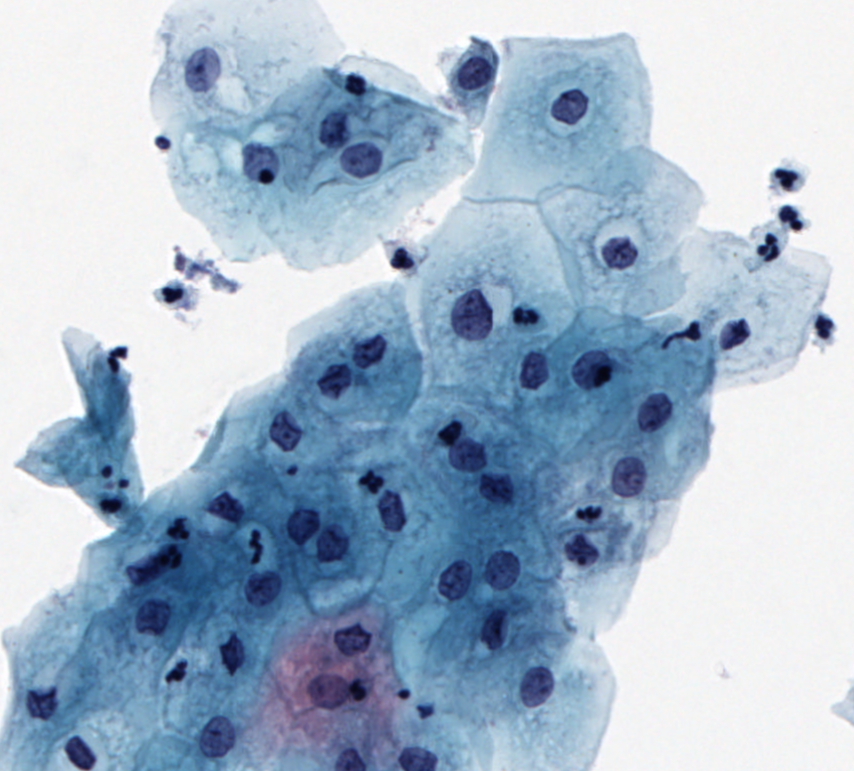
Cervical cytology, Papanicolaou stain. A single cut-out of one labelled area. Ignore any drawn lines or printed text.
{"finding": "intermediate squamous cell(s)", "category": "normal cellular component"}